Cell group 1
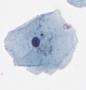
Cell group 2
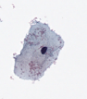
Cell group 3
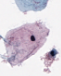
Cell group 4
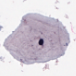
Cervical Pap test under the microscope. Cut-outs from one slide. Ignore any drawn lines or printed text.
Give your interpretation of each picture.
Cell group 1: intermediate squamous cell(s)
Cell group 2: superficial squamous cell(s)
Cell group 3: superficial squamous cell(s)
Cell group 4: superficial squamous cell(s)